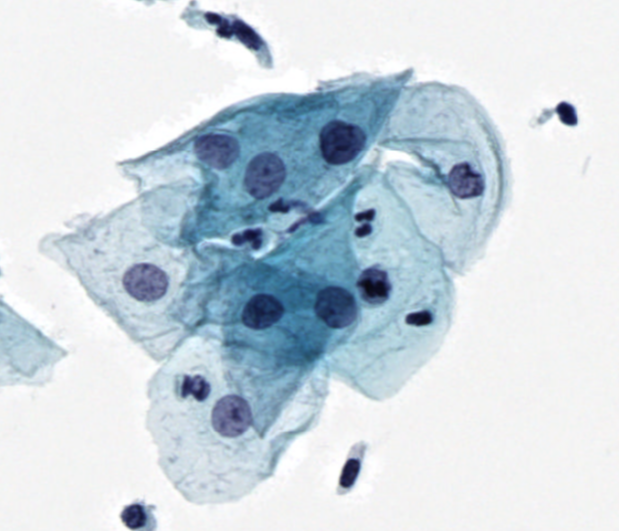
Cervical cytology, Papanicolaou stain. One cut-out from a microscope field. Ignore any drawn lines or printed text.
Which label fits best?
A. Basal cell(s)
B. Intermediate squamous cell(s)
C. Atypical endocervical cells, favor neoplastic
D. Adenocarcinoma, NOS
B. Intermediate squamous cell(s)